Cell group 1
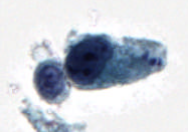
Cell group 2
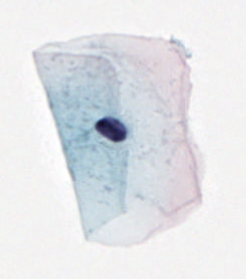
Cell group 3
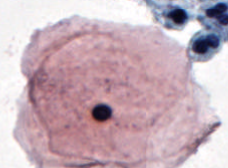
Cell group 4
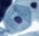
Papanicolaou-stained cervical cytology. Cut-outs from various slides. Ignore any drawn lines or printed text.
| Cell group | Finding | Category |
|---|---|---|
| 1 | high-grade squamous intraepithelial lesion (HSIL) | epithelial cell abnormality, squamous |
| 2 | superficial squamous cell(s) | normal cellular component |
| 3 | superficial squamous cell(s) | normal cellular component |
| 4 | squamous metaplasia | non-neoplastic finding |